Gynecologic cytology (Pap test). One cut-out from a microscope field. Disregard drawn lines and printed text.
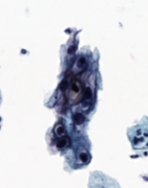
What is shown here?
LSIL. Category: epithelial cell abnormality, squamous.